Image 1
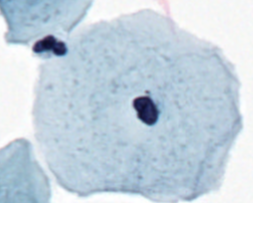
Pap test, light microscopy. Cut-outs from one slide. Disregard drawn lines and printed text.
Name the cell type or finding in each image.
Intermediate squamous cell(s). Category: normal cellular component.
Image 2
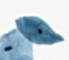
Squamous metaplasia.
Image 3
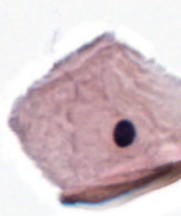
Seen here: superficial squamous cell(s) (category: normal cellular component).